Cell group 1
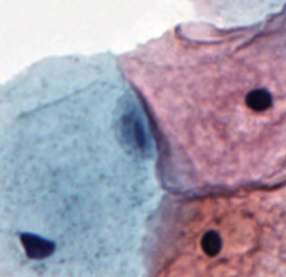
Cervical cytology, Papanicolaou stain.
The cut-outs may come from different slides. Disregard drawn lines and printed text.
Finding: Trichomonas vaginalis
Category: organism
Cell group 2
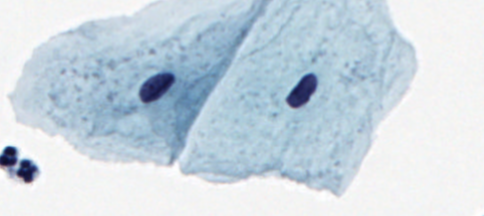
Finding: intermediate squamous cell(s)
Category: normal cellular component
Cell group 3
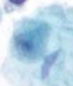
Finding: Trichomonas vaginalis
Category: organism